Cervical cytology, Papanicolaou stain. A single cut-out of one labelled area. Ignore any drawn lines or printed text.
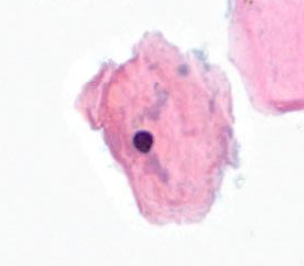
Interpretation: superficial squamous cell(s).